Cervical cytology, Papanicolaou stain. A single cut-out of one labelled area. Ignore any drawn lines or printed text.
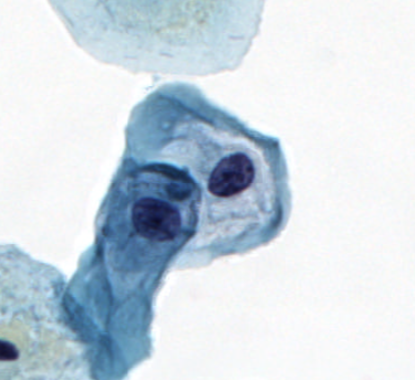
Finding: atypical squamous cells of undetermined significance (ASC-US)
Category: epithelial cell abnormality, squamous